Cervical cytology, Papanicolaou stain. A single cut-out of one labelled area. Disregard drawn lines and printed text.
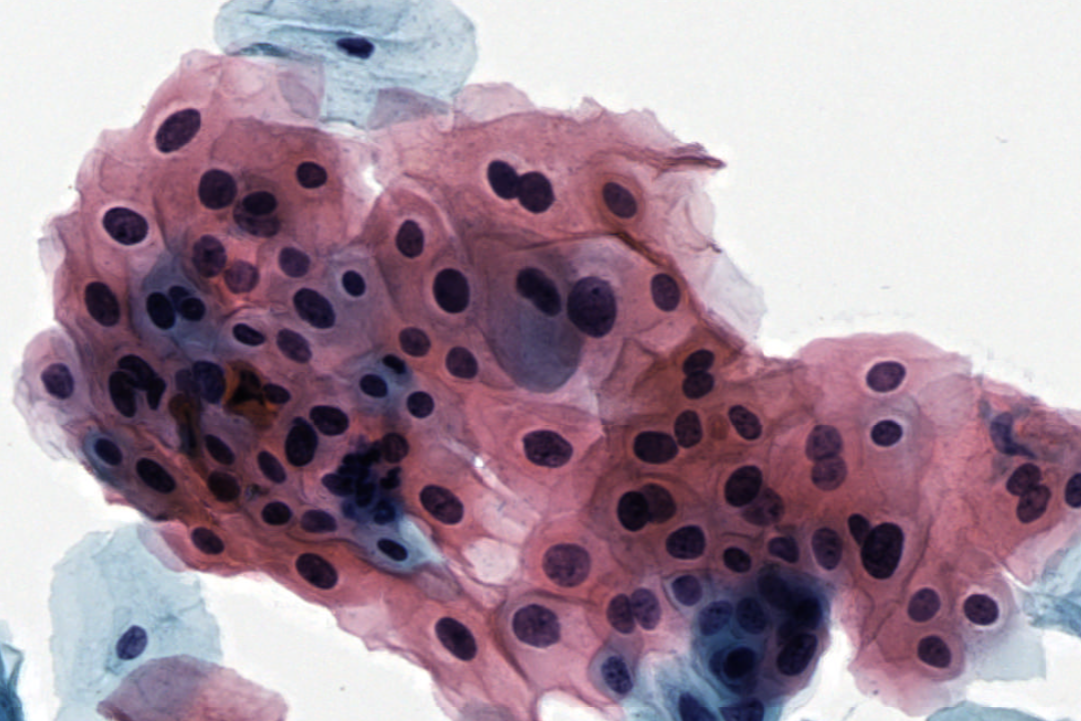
This shows ASC-US.